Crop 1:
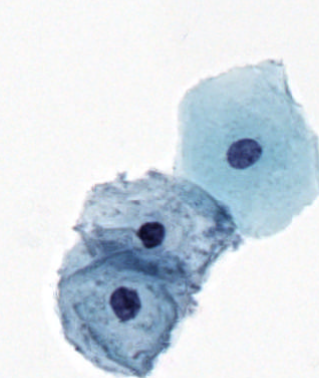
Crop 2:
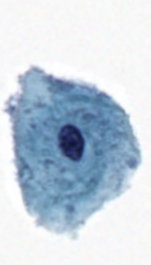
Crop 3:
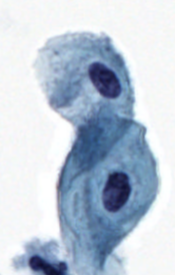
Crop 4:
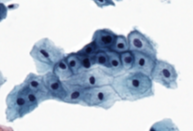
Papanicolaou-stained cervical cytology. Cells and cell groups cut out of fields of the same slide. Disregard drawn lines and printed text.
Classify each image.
Crop 1: intermediate squamous cell(s)
Crop 2: intermediate squamous cell(s)
Crop 3: intermediate squamous cell(s)
Crop 4: intermediate squamous cell(s)